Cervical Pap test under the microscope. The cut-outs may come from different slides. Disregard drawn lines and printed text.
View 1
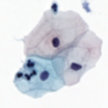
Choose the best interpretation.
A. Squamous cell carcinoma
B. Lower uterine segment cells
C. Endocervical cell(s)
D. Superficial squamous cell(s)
D. Superficial squamous cell(s)
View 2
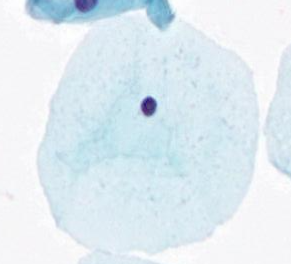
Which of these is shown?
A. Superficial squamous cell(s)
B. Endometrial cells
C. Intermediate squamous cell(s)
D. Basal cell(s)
A. Superficial squamous cell(s)
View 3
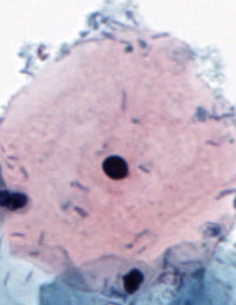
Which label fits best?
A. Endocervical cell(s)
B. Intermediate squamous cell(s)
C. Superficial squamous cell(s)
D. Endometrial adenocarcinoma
C. Superficial squamous cell(s)